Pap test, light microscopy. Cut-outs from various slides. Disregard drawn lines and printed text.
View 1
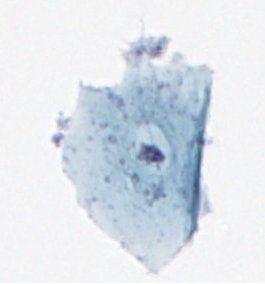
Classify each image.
Squamous cell(s) with a perinuclear halo.
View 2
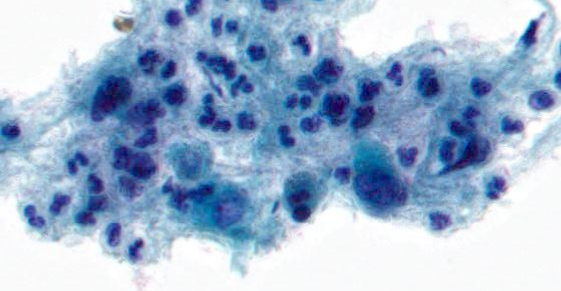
The finding here is atypical squamous cells, cannot exclude HSIL (ASC-H).
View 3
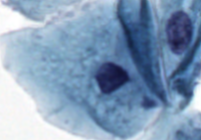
Interpretation: intermediate squamous cell(s).
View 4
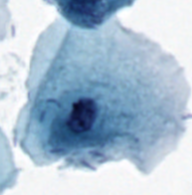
Interpretation: intermediate squamous cell(s).
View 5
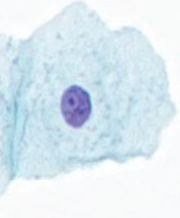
The finding here is intermediate squamous cell(s).
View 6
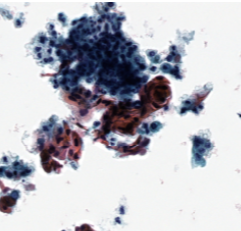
Squamous cell carcinoma. Category: epithelial cell abnormality, squamous.